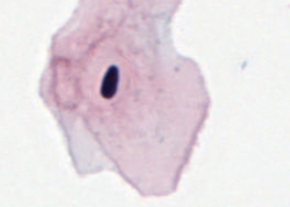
Papanicolaou-stained cervical cytology.
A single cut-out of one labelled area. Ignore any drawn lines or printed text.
This shows superficial squamous cell(s).